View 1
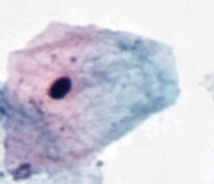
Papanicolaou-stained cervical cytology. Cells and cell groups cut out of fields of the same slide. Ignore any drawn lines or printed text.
{"finding": "superficial squamous cell(s)", "category": "normal cellular component"}
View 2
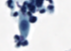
{"finding": "squamous metaplasia", "category": "non-neoplastic finding"}